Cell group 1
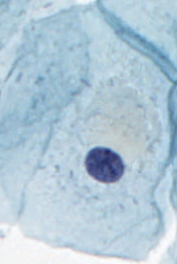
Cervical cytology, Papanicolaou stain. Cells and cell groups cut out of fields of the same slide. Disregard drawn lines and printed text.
Finding: intermediate squamous cell(s)
Category: normal cellular component
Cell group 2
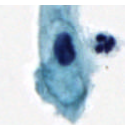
Finding: squamous metaplasia
Category: non-neoplastic finding
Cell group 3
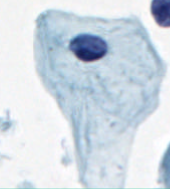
Finding: intermediate squamous cell(s)
Category: normal cellular component
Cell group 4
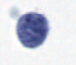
Finding: lymphocyte(s)
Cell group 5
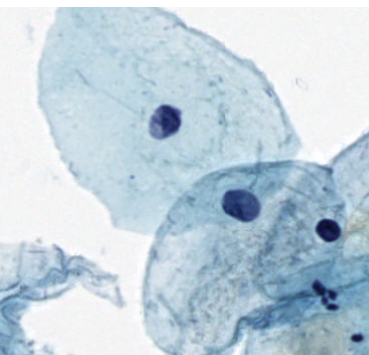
Finding: intermediate squamous cell(s)
Category: normal cellular component
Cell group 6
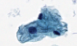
Finding: squamous metaplasia
Category: non-neoplastic finding